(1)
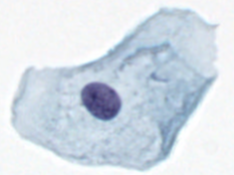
Pap test, light microscopy.
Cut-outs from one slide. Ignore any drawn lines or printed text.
Finding: intermediate squamous cell(s)
Category: normal cellular component
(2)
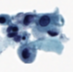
Finding: ASC-H
Category: epithelial cell abnormality, squamous
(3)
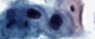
Finding: LSIL
Category: epithelial cell abnormality, squamous
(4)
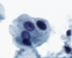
Finding: ASC-H
Category: epithelial cell abnormality, squamous
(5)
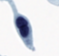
Finding: ASC-H
Category: epithelial cell abnormality, squamous
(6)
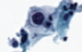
Finding: LSIL
Category: epithelial cell abnormality, squamous
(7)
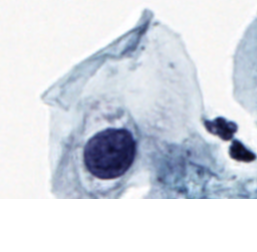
Finding: LSIL
Category: epithelial cell abnormality, squamous
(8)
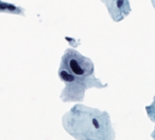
Finding: ASC-H
Category: epithelial cell abnormality, squamous